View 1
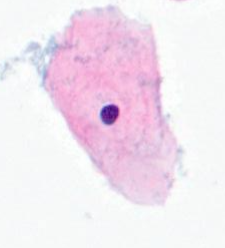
Pap test, light microscopy.
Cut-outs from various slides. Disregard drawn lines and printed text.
Read as superficial squamous cell(s).
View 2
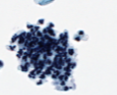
This shows polymorphonuclear neutrophil(s).
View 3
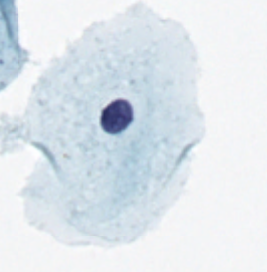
Intermediate squamous cell(s). Category: normal cellular component.
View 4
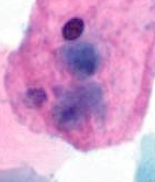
Interpretation: Trichomonas vaginalis.
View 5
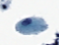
Squamous metaplasia.
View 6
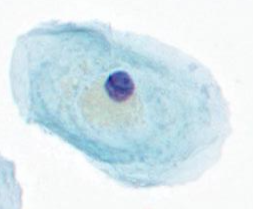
Seen here: intermediate squamous cell(s) (category: normal cellular component).
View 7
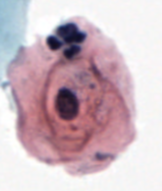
Read as atypical squamous cells of undetermined significance (ASC-US).
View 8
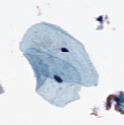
Interpretation: intermediate squamous cell(s).